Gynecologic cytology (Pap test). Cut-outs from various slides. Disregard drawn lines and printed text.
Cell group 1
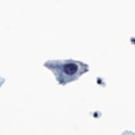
Read as low-grade squamous intraepithelial lesion (LSIL).
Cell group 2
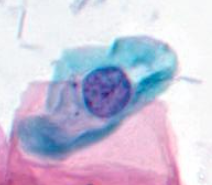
Seen here: low-grade squamous intraepithelial lesion (LSIL) (category: epithelial cell abnormality, squamous).
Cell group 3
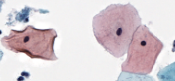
Interpretation: superficial squamous cell(s).
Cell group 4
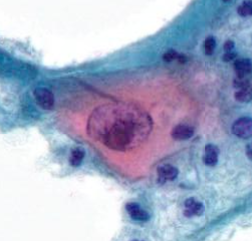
Seen here: squamous cell carcinoma (SCC) (category: epithelial cell abnormality, squamous).